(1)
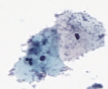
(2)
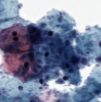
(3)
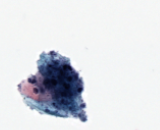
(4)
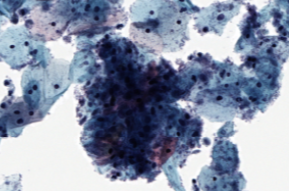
Gynecologic cytology (Pap test).
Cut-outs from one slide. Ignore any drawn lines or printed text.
Image 1: Gardnerella vaginalis
Image 2: Gardnerella vaginalis
Image 3: Gardnerella vaginalis
Image 4: Gardnerella vaginalis